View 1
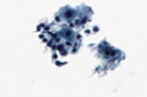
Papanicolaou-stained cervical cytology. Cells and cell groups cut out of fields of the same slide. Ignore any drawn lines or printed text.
Seen here: squamous metaplasia (category: non-neoplastic finding).
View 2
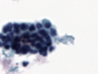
The finding here is endocervical cell(s).
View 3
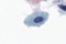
Atypical squamous cells of undetermined significance (ASC-US).
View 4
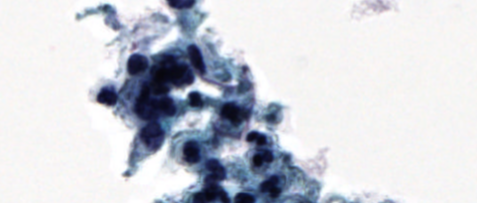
This shows polymorphonuclear neutrophil(s).
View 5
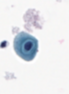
Interpretation: LSIL.
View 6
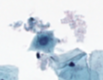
The finding here is atypical squamous cells of undetermined significance (ASC-US).